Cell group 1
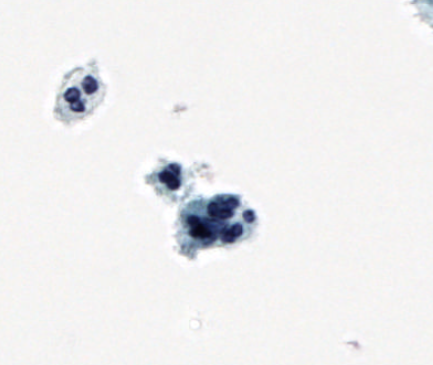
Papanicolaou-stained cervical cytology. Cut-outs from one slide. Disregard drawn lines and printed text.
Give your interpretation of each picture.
Polymorphonuclear neutrophil(s).
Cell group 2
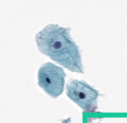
Interpretation: intermediate squamous cell(s).
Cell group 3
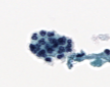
Read as polymorphonuclear neutrophil(s).
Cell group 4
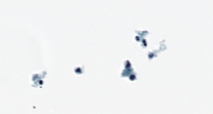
Interpretation: polymorphonuclear neutrophil(s).
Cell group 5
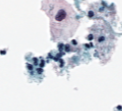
Read as polymorphonuclear neutrophil(s).
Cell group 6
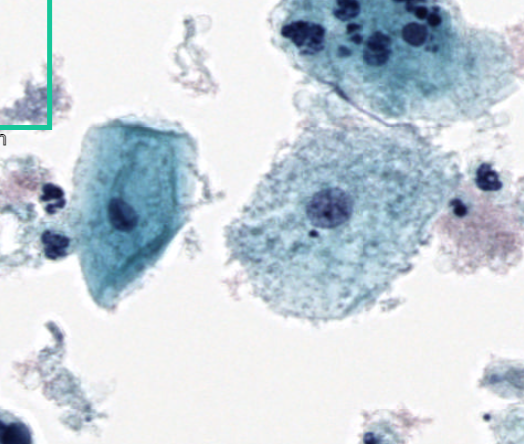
The finding here is Gardnerella vaginalis (shift in flora suggestive of bacterial vaginosis).
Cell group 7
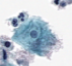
This shows intermediate squamous cell(s).
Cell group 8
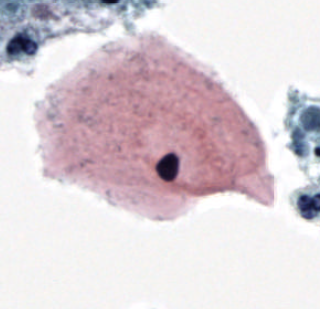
Seen here: superficial squamous cell(s) (category: normal cellular component).